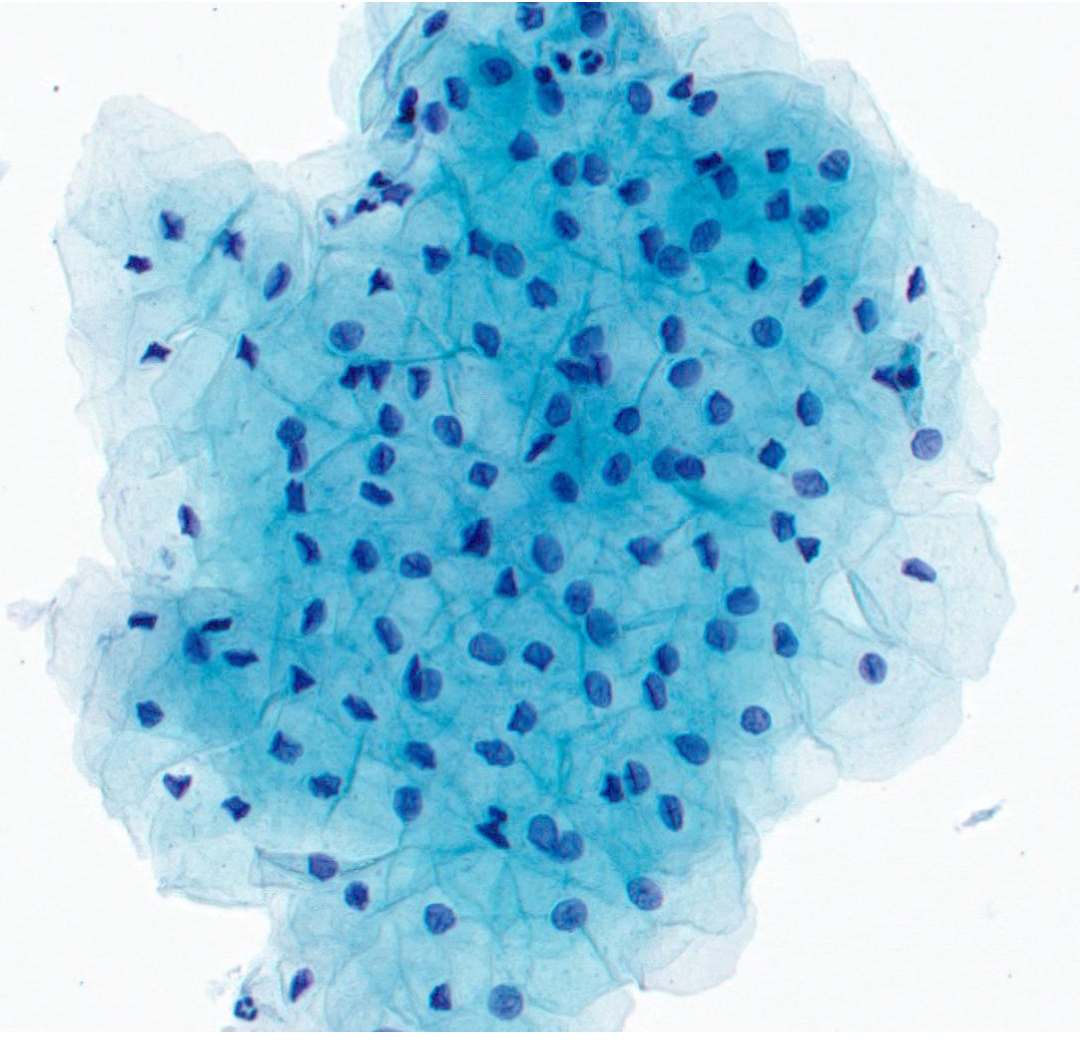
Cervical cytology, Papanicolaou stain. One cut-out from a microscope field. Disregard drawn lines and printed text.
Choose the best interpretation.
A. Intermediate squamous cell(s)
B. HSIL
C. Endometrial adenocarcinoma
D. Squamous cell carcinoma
A. Intermediate squamous cell(s)